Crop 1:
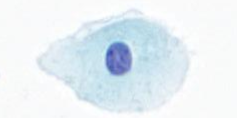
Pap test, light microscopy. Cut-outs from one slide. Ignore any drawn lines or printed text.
This shows intermediate squamous cell(s).
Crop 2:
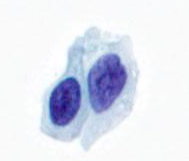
Seen here: high-grade squamous intraepithelial lesion (HSIL) (category: epithelial cell abnormality, squamous).
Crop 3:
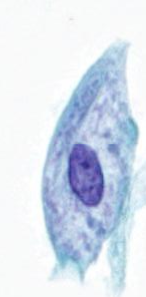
The finding here is ASC-US.
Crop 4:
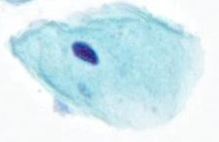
Interpretation: superficial squamous cell(s).
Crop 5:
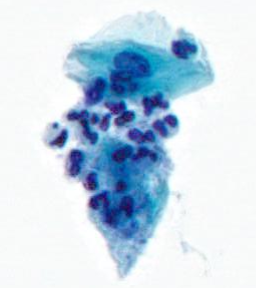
Interpretation: polymorphonuclear neutrophil(s).